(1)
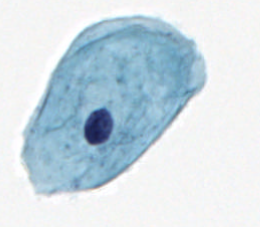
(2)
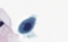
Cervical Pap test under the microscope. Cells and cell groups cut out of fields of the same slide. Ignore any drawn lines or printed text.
Image 1: intermediate squamous cell(s)
Image 2: parabasal cell(s)